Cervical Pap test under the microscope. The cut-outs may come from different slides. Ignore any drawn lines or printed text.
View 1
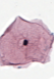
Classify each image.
Superficial squamous cell(s).
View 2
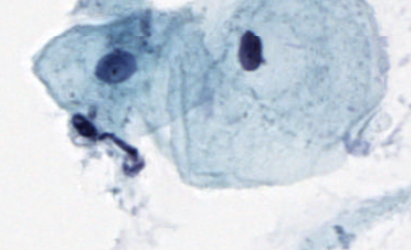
The finding here is intermediate squamous cell(s).
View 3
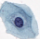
Intermediate squamous cell(s). Category: normal cellular component.
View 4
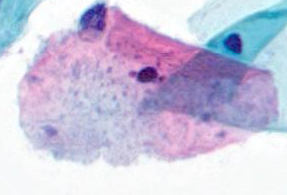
This shows superficial squamous cell(s).